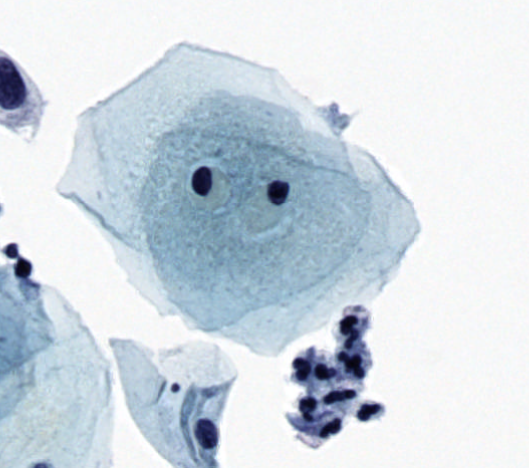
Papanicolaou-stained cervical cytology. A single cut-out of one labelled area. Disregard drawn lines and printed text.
Superficial squamous cell(s). Category: normal cellular component.